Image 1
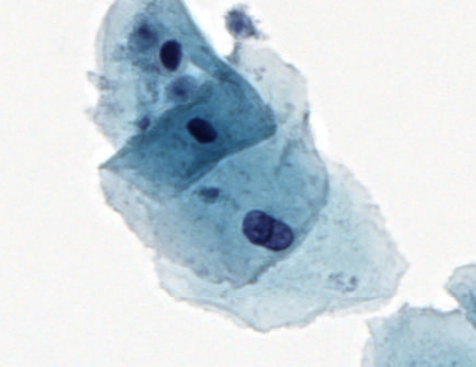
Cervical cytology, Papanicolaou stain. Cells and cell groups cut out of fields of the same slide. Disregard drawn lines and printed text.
{"finding": "intermediate squamous cell(s)", "category": "normal cellular component"}
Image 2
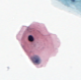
{"finding": "superficial squamous cell(s)", "category": "normal cellular component"}